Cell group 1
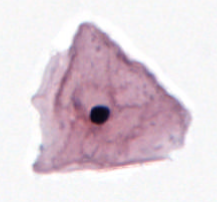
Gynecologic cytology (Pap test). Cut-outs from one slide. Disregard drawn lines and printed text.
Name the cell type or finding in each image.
The finding here is superficial squamous cell(s).
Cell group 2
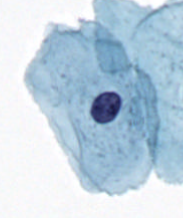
Intermediate squamous cell(s).
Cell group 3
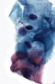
LSIL. Category: epithelial cell abnormality, squamous.
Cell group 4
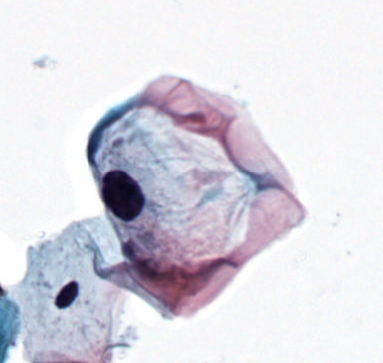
The finding here is LSIL.